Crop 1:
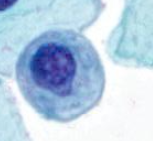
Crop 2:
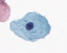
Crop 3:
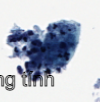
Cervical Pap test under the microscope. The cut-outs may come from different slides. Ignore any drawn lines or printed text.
{"crop_1": "ASC-H", "crop_2": "intermediate squamous cell(s)", "crop_3": "neutrophil(s)"}